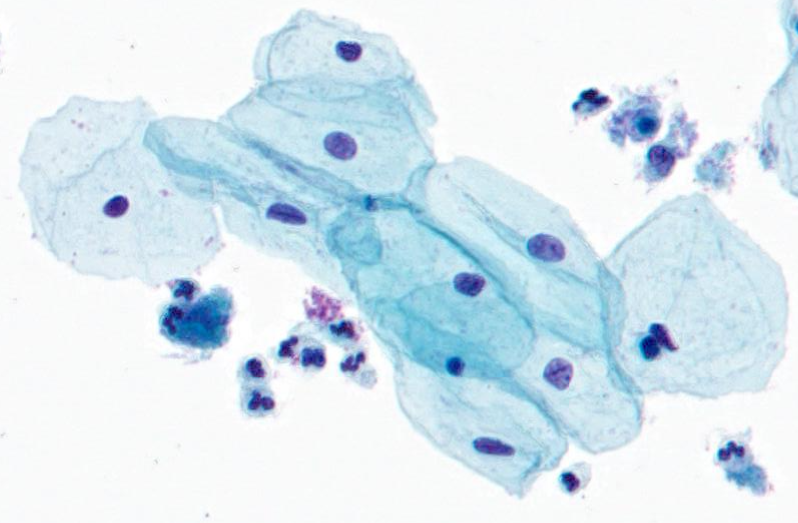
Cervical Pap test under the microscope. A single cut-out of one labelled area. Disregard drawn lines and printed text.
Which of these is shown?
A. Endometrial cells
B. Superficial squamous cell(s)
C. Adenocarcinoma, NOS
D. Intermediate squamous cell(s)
D. Intermediate squamous cell(s)